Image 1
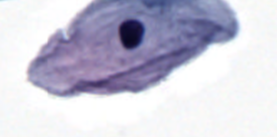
Cervical cytology, Papanicolaou stain.
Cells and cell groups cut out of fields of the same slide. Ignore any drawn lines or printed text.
Superficial squamous cell(s). Category: normal cellular component.
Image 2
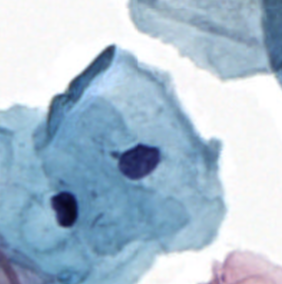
The finding here is intermediate squamous cell(s).
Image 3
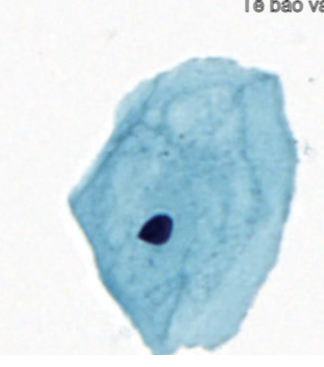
Superficial squamous cell(s).
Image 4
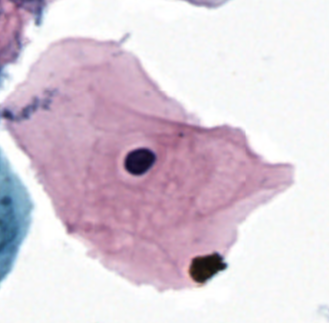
Superficial squamous cell(s). Category: normal cellular component.
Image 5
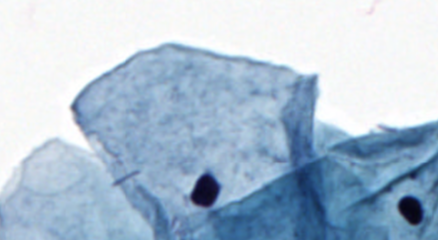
This shows superficial squamous cell(s).
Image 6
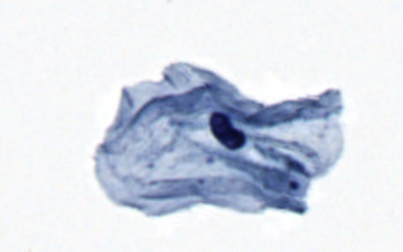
Read as superficial squamous cell(s).